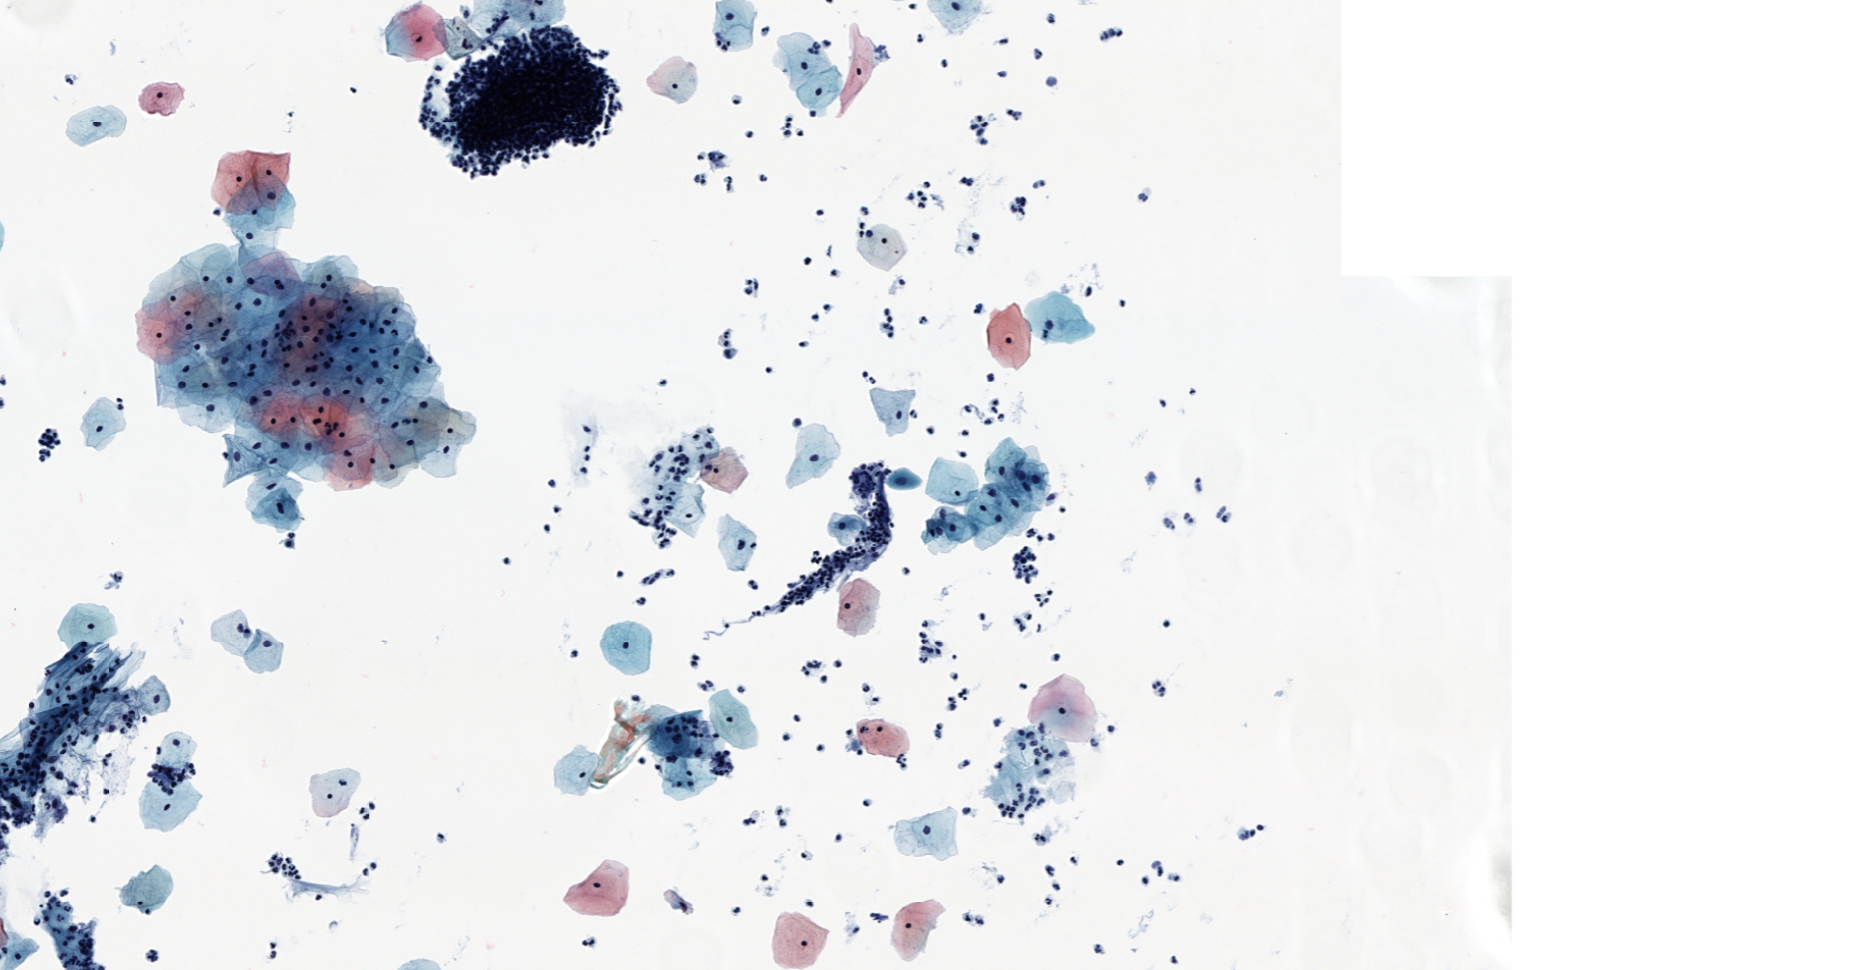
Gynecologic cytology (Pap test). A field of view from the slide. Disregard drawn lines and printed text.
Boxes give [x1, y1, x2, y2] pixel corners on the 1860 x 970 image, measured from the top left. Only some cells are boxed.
Squamous metaplasia at [863, 440, 957, 521]